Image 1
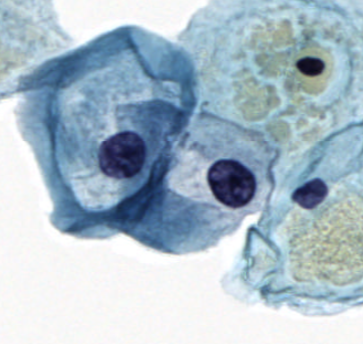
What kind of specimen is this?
Cervical cytology, Papanicolaou stain.
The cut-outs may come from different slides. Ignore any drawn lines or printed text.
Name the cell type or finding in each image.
LSIL. Category: epithelial cell abnormality, squamous.
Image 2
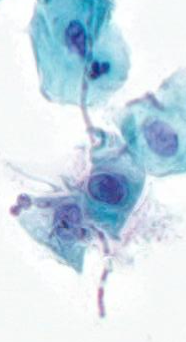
Interpretation: fungal organisms morphologically consistent with Candida spp.
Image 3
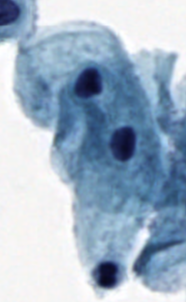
Superficial squamous cell(s). Category: normal cellular component.
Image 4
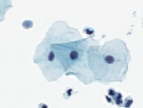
Intermediate squamous cell(s). Category: normal cellular component.